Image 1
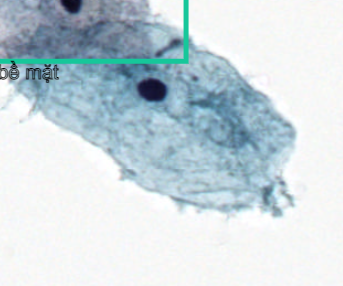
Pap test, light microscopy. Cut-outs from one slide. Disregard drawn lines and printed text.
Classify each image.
Seen here: intermediate squamous cell(s) (category: normal cellular component).
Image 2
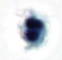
The finding here is polymorphonuclear neutrophil(s).
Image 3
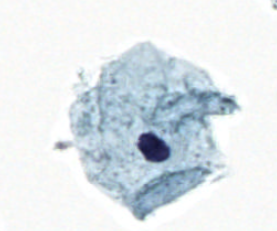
Interpretation: intermediate squamous cell(s).
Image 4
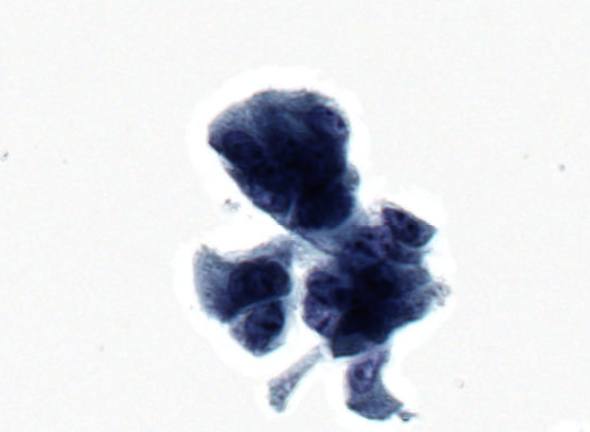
Atypical glandular cells, favor neoplastic (AGC-FN).
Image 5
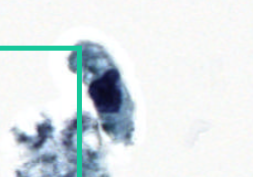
Atypical glandular cells, not otherwise specified (AGC-NOS). Category: epithelial cell abnormality, glandular.